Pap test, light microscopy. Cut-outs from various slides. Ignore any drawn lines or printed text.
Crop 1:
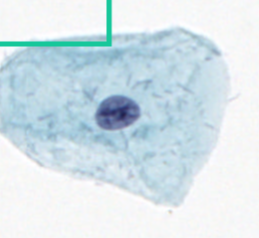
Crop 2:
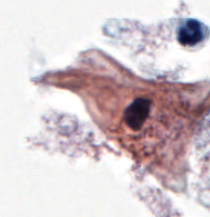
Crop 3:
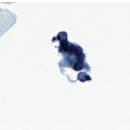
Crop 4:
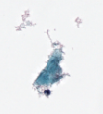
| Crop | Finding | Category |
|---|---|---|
| 1 | intermediate squamous cell(s) | normal cellular component |
| 2 | keratotic change | non-neoplastic finding |
| 3 | HSIL | epithelial cell abnormality, squamous |
| 4 | fungal organisms morphologically consistent with Candida spp. | organism |